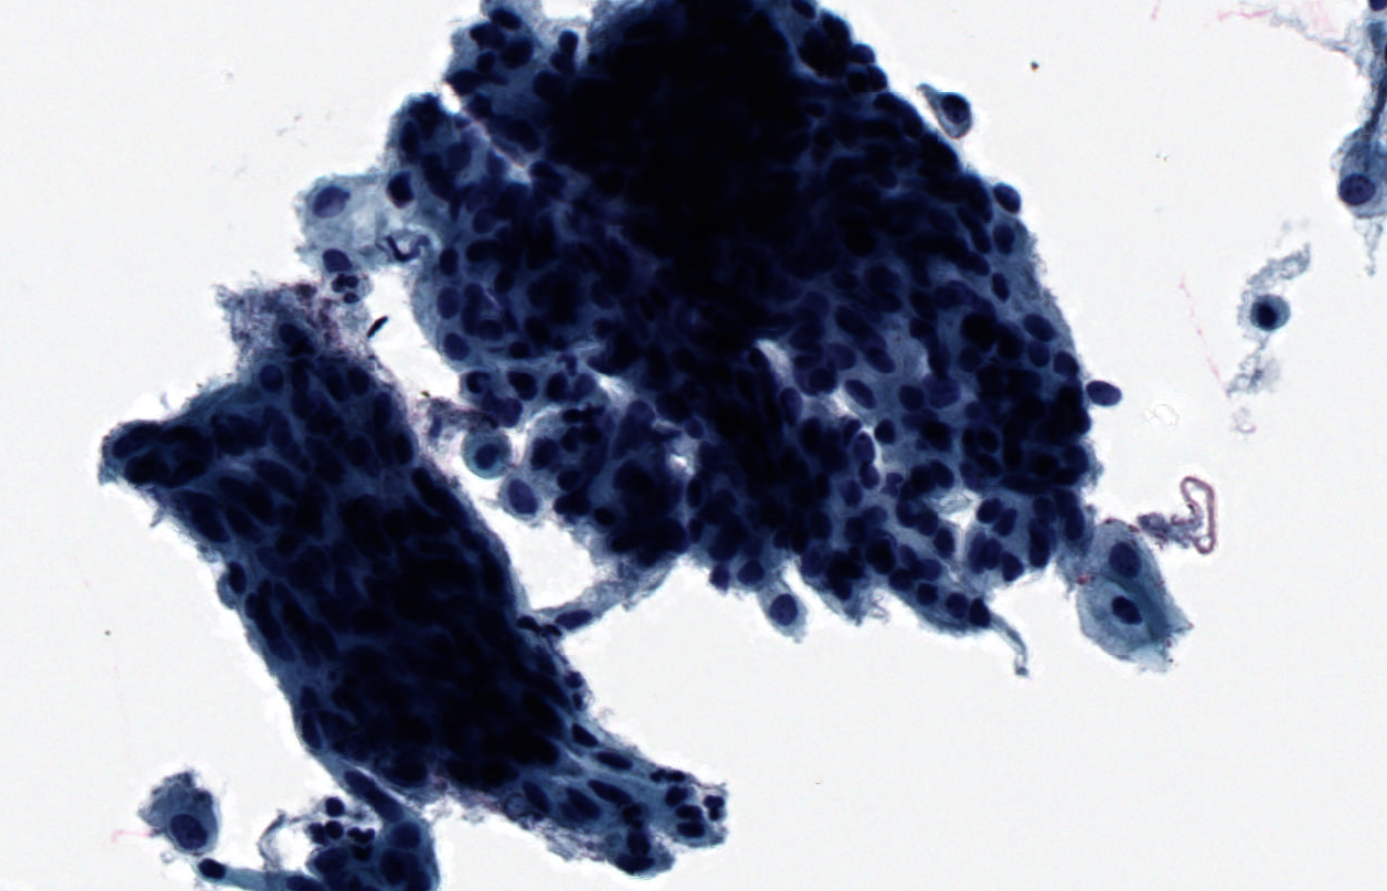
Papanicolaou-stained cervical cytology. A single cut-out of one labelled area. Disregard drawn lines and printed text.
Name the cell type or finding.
The finding here is endocervical glandular cell(s).